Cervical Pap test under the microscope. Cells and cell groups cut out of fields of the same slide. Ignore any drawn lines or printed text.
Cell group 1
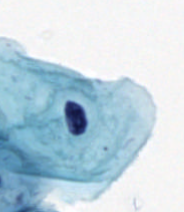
Intermediate squamous cell(s). Category: normal cellular component.
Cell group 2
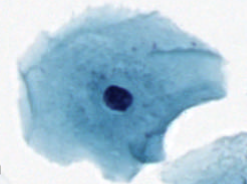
Read as intermediate squamous cell(s).
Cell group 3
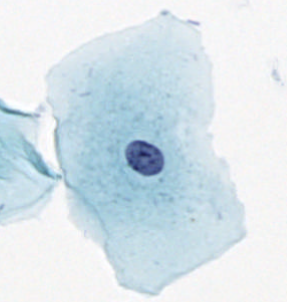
This shows intermediate squamous cell(s).
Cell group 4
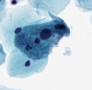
Intermediate squamous cell(s). Category: normal cellular component.